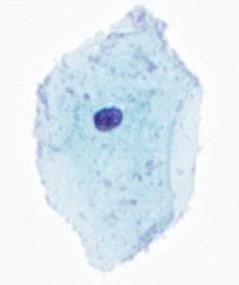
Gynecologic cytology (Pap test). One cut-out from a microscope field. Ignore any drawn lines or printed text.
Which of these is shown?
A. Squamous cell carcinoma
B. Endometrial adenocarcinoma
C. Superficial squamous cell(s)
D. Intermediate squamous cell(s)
D. Intermediate squamous cell(s)